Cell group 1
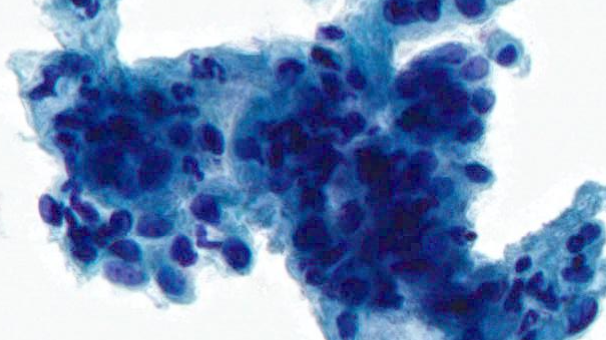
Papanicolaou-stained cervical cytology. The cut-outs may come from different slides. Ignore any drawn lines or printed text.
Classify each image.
Atypical endocervical cells, favor neoplastic. Category: epithelial cell abnormality, glandular.
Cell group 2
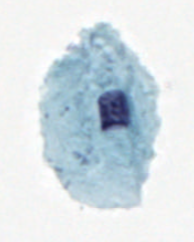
Intermediate squamous cell(s).
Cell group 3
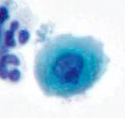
Squamous metaplasia. Category: non-neoplastic finding.
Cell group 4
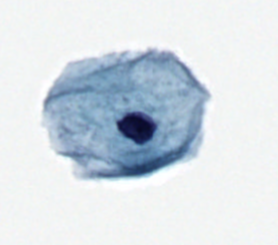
This shows intermediate squamous cell(s).
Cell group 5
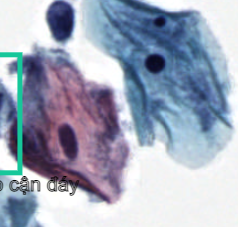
Interpretation: superficial squamous cell(s).
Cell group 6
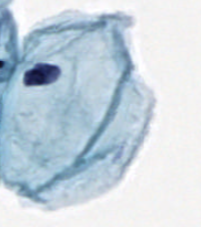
Superficial squamous cell(s).
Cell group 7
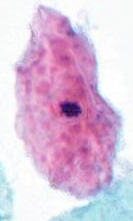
Read as superficial squamous cell(s).
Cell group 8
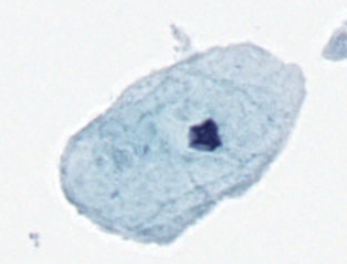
This shows superficial squamous cell(s).